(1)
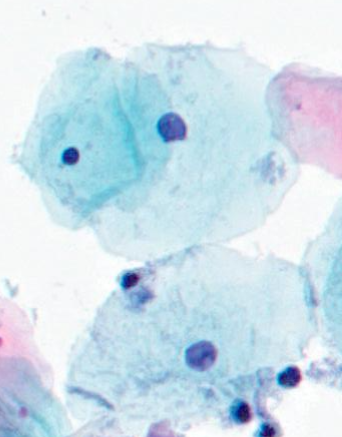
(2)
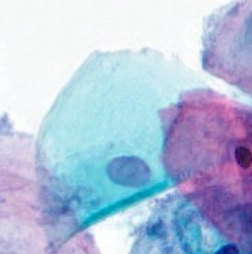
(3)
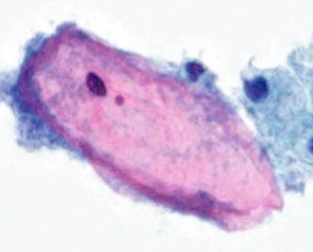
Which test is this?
Gynecologic cytology (Pap test).
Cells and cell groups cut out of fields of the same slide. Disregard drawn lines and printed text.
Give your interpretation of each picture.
Image 1: intermediate squamous cell(s)
Image 2: intermediate squamous cell(s)
Image 3: superficial squamous cell(s)